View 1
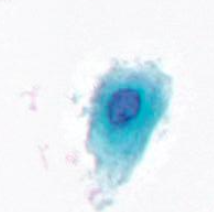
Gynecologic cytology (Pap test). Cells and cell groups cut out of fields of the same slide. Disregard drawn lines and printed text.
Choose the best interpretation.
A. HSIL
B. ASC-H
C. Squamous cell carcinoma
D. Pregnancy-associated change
B. ASC-H
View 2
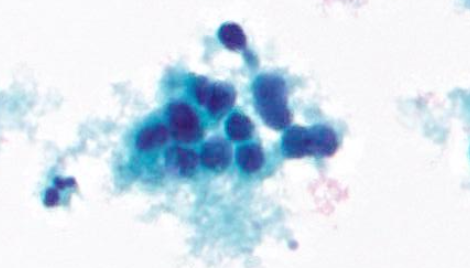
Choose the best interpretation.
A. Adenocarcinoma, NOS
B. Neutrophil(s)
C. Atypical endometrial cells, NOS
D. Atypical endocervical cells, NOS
D. Atypical endocervical cells, NOS
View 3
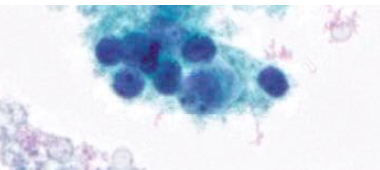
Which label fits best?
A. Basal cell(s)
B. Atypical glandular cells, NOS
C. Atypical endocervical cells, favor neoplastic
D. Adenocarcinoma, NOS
D. Adenocarcinoma, NOS